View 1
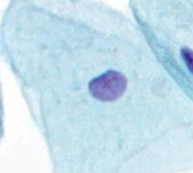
Cervical Pap test under the microscope.
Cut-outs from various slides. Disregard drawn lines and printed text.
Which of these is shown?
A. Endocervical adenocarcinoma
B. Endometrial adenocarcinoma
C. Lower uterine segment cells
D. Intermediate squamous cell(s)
D. Intermediate squamous cell(s)
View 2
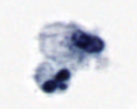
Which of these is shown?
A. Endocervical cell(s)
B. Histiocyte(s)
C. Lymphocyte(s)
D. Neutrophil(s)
D. Neutrophil(s)
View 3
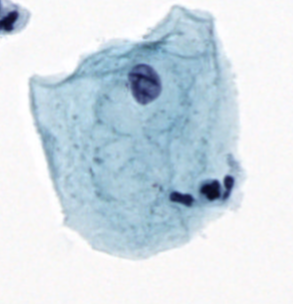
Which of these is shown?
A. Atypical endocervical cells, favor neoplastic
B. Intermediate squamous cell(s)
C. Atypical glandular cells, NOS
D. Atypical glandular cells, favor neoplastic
B. Intermediate squamous cell(s)